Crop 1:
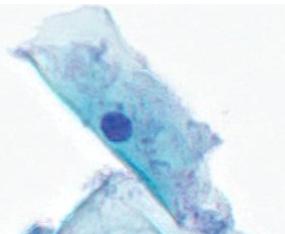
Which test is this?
Cervical Pap test under the microscope.
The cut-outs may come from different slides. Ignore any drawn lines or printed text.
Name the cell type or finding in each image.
The finding here is intermediate squamous cell(s).
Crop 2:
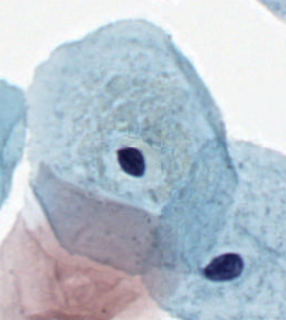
Read as intermediate squamous cell(s).